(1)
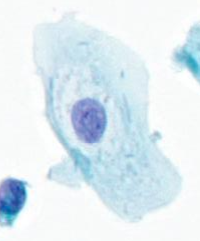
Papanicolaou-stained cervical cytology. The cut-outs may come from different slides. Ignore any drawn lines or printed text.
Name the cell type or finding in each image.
ASC-US.
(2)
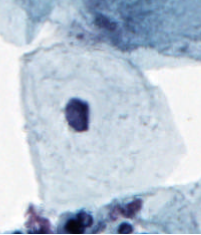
Read as intermediate squamous cell(s).
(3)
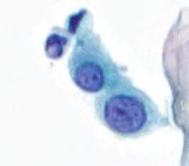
HSIL. Category: epithelial cell abnormality, squamous.
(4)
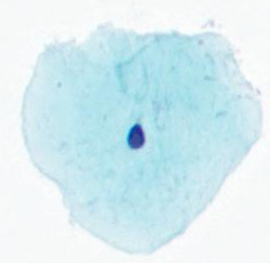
This shows superficial squamous cell(s).